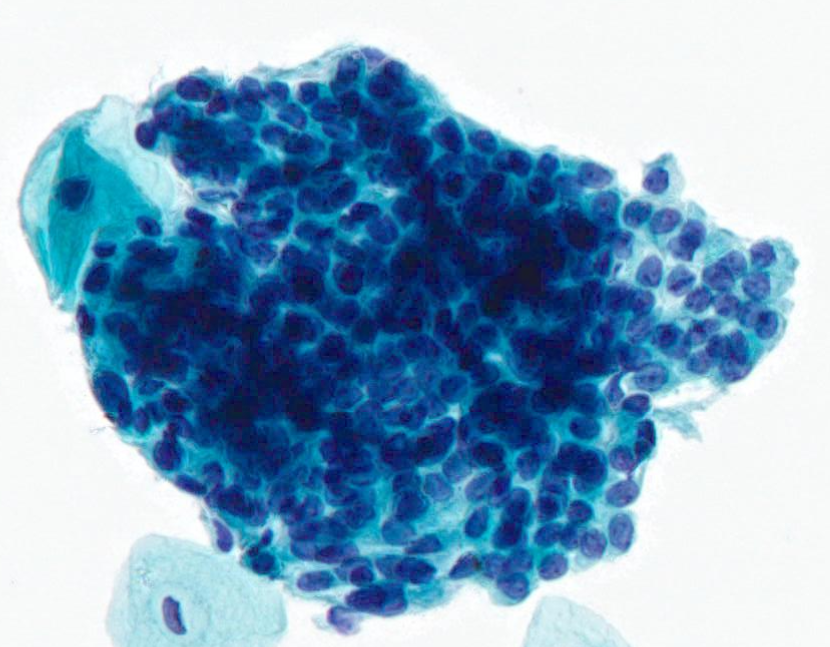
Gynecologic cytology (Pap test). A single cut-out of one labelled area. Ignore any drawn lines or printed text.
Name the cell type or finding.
Endocervical glandular cell(s).